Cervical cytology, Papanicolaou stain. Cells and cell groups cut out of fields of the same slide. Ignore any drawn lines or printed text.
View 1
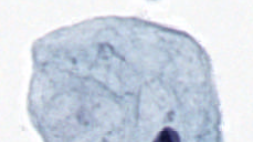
Finding: superficial squamous cell(s)
Category: normal cellular component
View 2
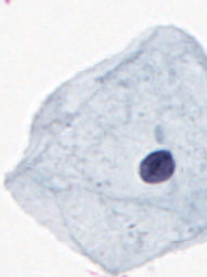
Finding: intermediate squamous cell(s)
Category: normal cellular component
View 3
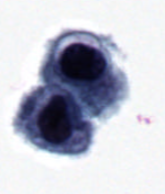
Finding: HSIL
Category: epithelial cell abnormality, squamous
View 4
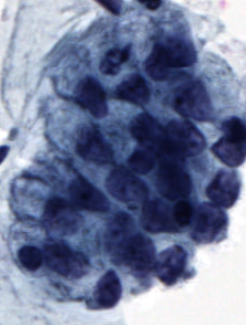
Finding: endocervical cell(s)
Category: normal cellular component
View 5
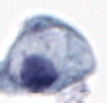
Finding: low-grade squamous intraepithelial lesion (LSIL)
Category: epithelial cell abnormality, squamous
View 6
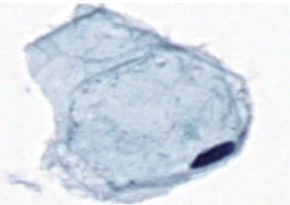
Finding: superficial squamous cell(s)
Category: normal cellular component